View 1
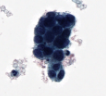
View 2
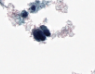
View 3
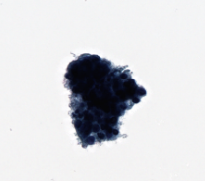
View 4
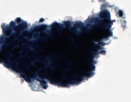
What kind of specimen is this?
Cervical cytology, Papanicolaou stain.
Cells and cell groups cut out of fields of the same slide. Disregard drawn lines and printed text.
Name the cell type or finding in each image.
View 1: atypical glandular cells, not otherwise specified (AGC-NOS)
View 2: atypical glandular cells, not otherwise specified (AGC-NOS)
View 3: atypical glandular cells, not otherwise specified (AGC-NOS)
View 4: atypical glandular cells, not otherwise specified (AGC-NOS)